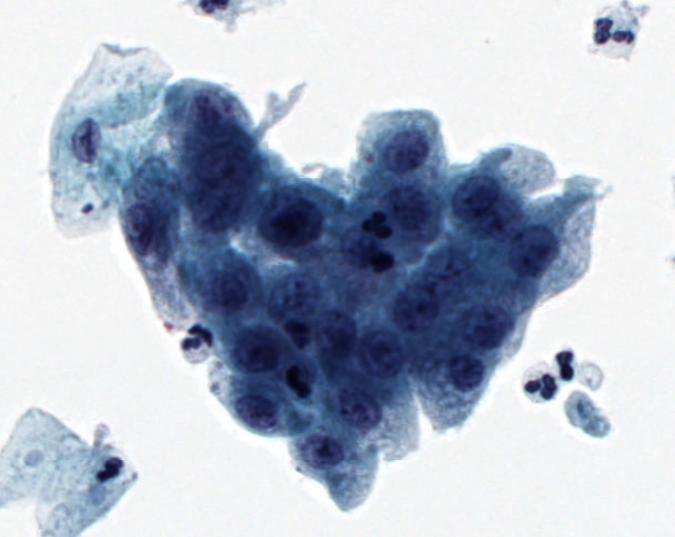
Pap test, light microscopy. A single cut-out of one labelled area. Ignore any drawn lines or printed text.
Parabasal cell(s).